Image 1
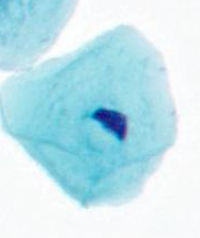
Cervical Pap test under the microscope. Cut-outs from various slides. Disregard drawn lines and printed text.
Finding: superficial squamous cell(s)
Category: normal cellular component
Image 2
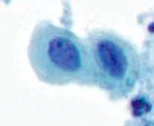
Finding: parabasal cell(s)
Category: normal cellular component
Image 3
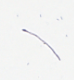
Finding: Candida spp.
Category: organism